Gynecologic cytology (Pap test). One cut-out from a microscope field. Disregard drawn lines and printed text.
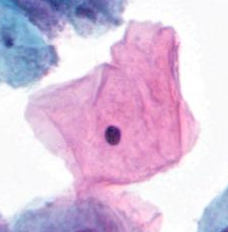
Read as superficial squamous cell(s).